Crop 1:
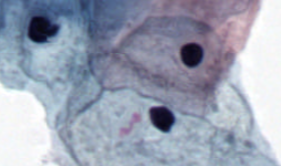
Gynecologic cytology (Pap test).
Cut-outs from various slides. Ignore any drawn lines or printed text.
This shows superficial squamous cell(s).
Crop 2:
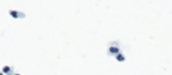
Interpretation: polymorphonuclear neutrophil(s).